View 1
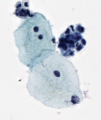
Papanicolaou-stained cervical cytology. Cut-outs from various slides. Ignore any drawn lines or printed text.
Finding: intermediate squamous cell(s)
Category: normal cellular component
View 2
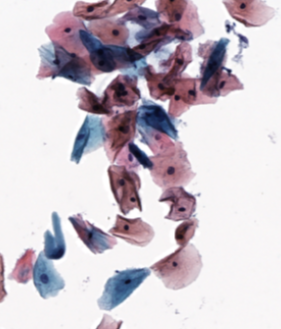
Finding: superficial squamous cell(s)
Category: normal cellular component